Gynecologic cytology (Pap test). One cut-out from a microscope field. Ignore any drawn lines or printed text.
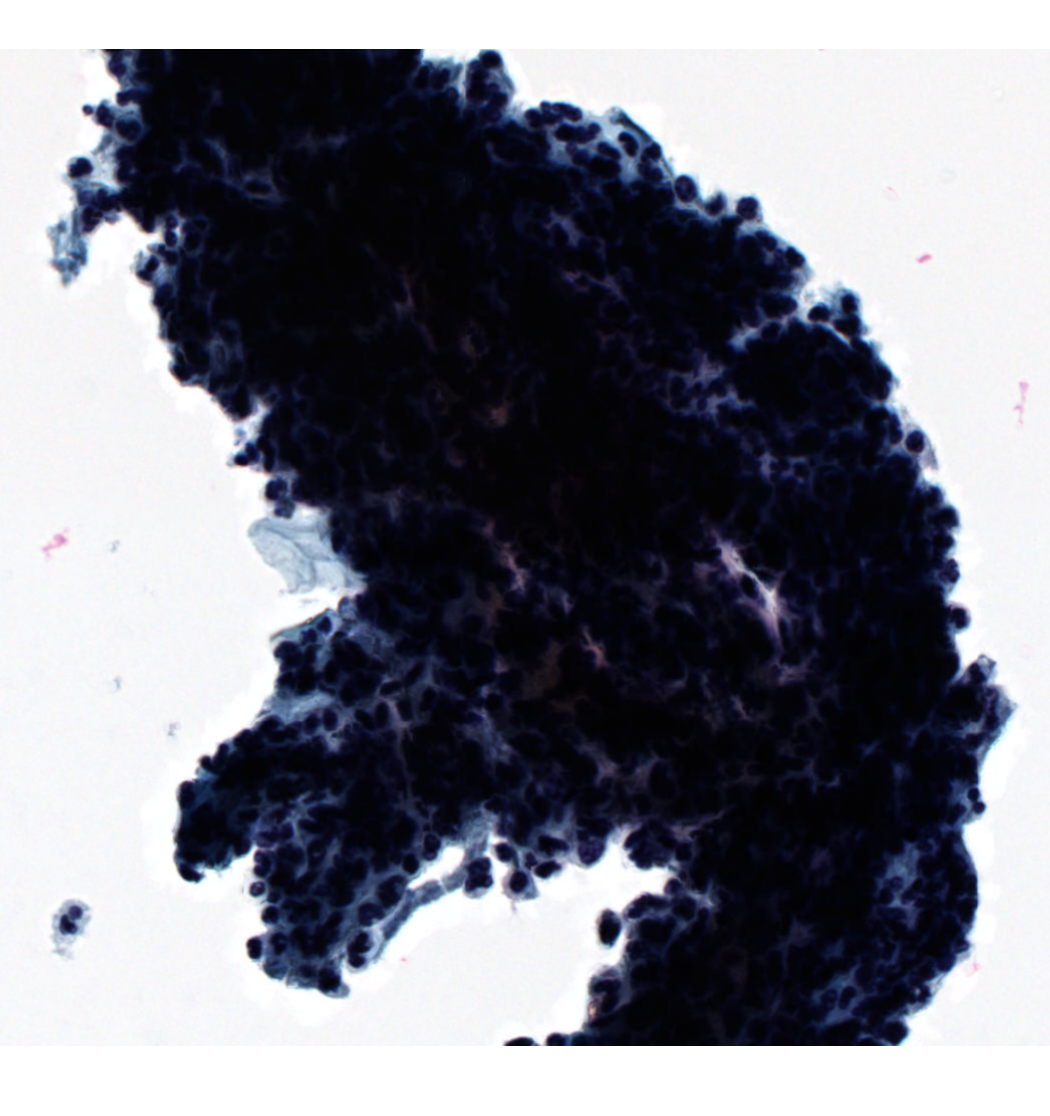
{"finding": "neutrophil(s)"}